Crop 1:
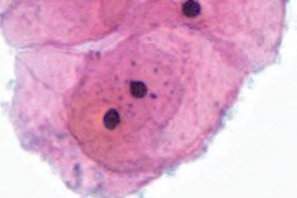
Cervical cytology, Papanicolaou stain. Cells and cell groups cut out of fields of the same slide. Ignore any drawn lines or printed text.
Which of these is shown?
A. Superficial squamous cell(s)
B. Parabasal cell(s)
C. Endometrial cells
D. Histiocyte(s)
A. Superficial squamous cell(s)
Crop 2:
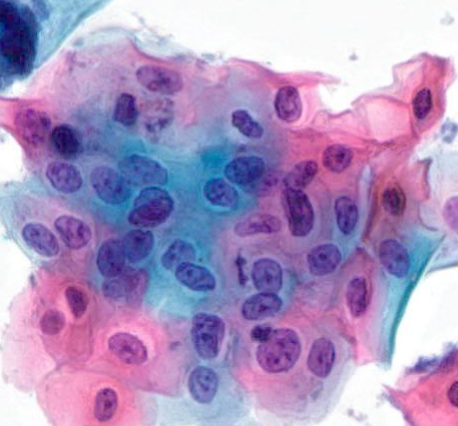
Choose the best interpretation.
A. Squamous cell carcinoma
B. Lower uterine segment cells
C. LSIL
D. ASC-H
C. LSIL
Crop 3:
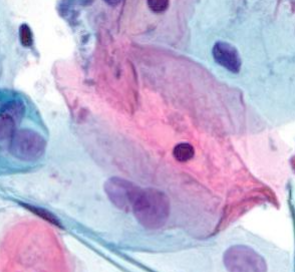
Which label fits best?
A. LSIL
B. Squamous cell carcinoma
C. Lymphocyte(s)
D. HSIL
A. LSIL